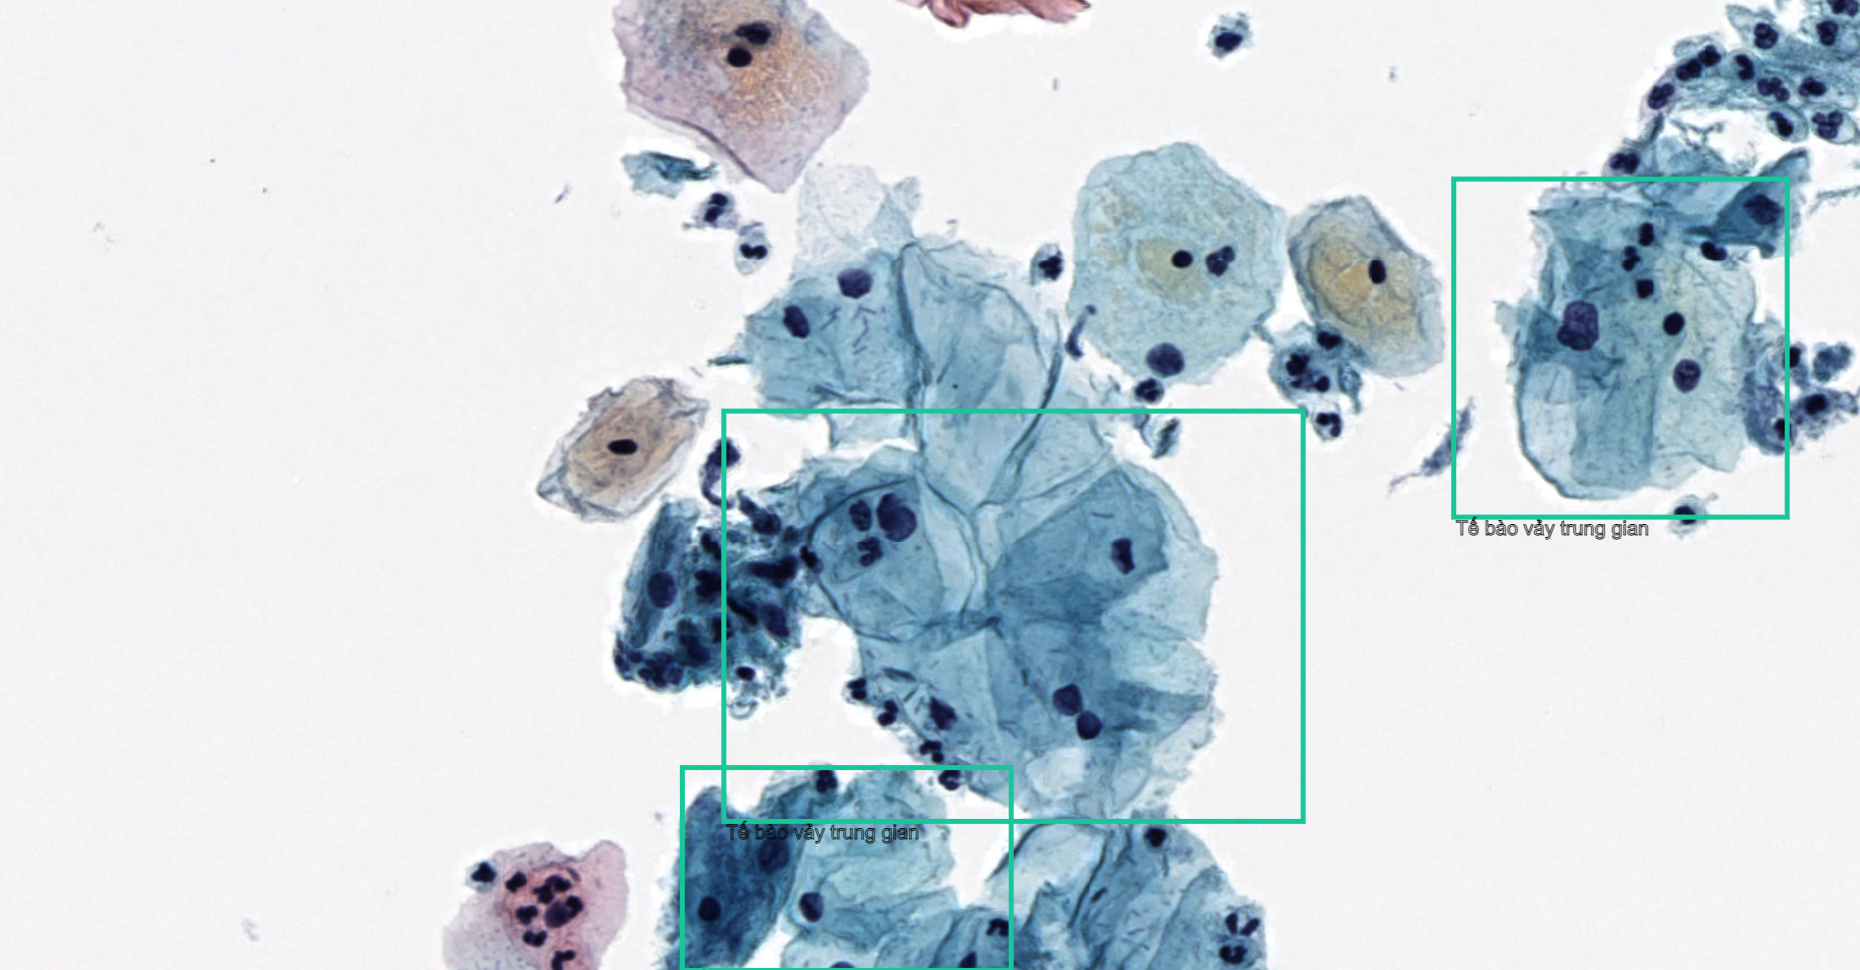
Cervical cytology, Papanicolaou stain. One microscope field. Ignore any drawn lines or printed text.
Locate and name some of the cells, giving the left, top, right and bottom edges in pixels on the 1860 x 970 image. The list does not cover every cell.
Superficial squamous cell(s) at left=556, top=368, right=685, bottom=506
Superficial squamous cell(s) at left=572, top=0, right=901, bottom=194
Intermediate squamous cell(s) at left=682, top=768, right=1011, bottom=970
ASC-US at left=724, top=411, right=1303, bottom=821
ASC-US at left=1454, top=179, right=1787, bottom=517